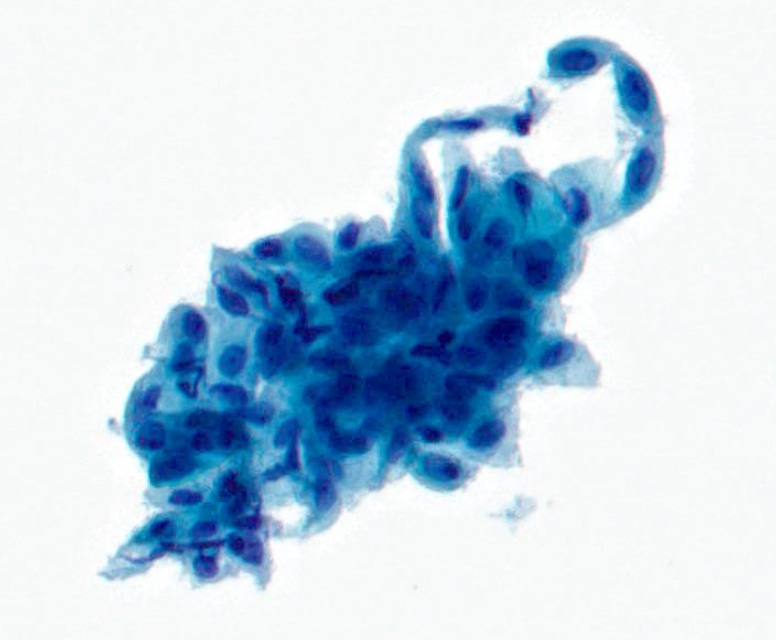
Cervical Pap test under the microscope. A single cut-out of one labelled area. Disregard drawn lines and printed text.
Finding: parabasal cell(s)
Category: normal cellular component